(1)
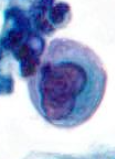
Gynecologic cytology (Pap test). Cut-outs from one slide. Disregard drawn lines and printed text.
HSIL. Category: epithelial cell abnormality, squamous.
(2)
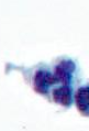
Neutrophil(s).
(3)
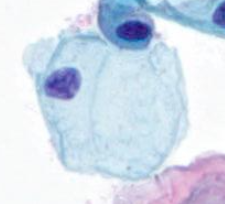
ASC-US. Category: epithelial cell abnormality, squamous.
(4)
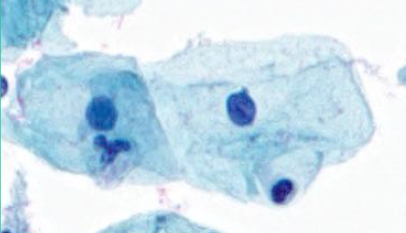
This shows intermediate squamous cell(s).